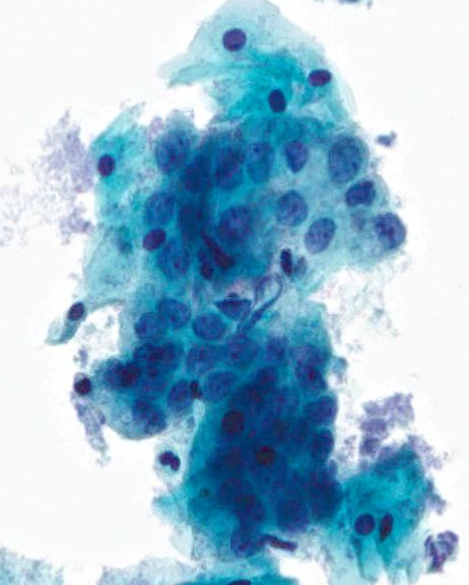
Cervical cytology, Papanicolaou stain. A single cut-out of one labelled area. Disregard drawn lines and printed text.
Endocervical cell(s). Category: normal cellular component.